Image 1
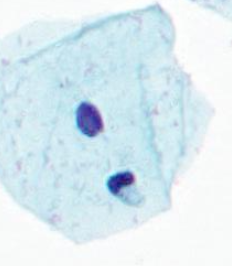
Pap test, light microscopy.
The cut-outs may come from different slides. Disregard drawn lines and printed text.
Finding: superficial squamous cell(s)
Category: normal cellular component
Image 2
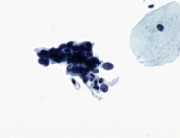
Finding: atypical squamous cells, cannot exclude HSIL (ASC-H)
Category: epithelial cell abnormality, squamous
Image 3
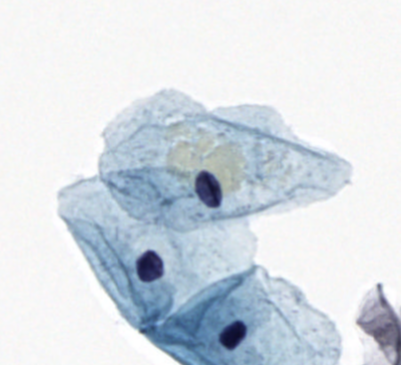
Finding: intermediate squamous cell(s)
Category: normal cellular component